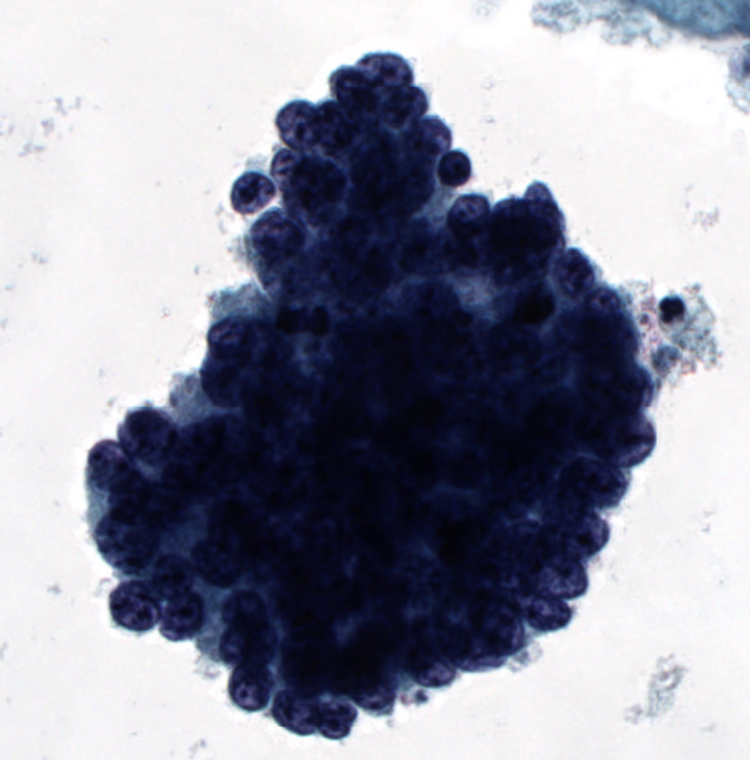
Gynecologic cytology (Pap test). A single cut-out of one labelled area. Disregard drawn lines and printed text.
Read as adenocarcinoma in situ.